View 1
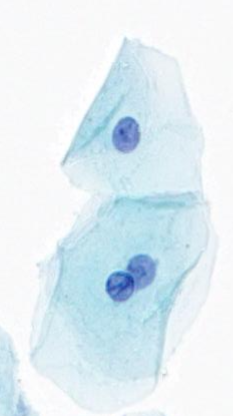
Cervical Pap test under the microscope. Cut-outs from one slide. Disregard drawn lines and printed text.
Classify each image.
Read as intermediate squamous cell(s).
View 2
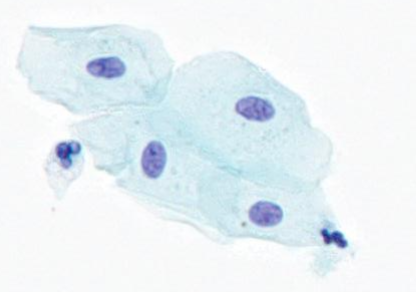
The finding here is intermediate squamous cell(s).
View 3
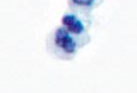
This shows polymorphonuclear neutrophil(s).
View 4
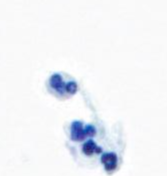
This shows polymorphonuclear neutrophil(s).
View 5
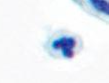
Read as polymorphonuclear neutrophil(s).
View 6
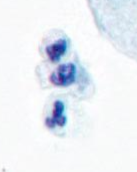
The finding here is polymorphonuclear neutrophil(s).